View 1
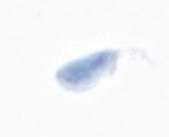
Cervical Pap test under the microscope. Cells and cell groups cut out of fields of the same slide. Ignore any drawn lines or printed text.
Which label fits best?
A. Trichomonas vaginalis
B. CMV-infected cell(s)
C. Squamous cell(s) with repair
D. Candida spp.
A. Trichomonas vaginalis
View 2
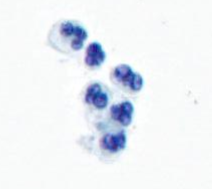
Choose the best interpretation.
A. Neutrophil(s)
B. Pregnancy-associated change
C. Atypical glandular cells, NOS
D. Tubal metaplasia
A. Neutrophil(s)